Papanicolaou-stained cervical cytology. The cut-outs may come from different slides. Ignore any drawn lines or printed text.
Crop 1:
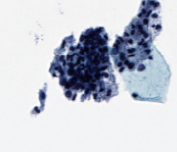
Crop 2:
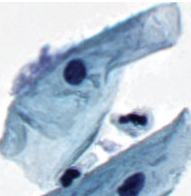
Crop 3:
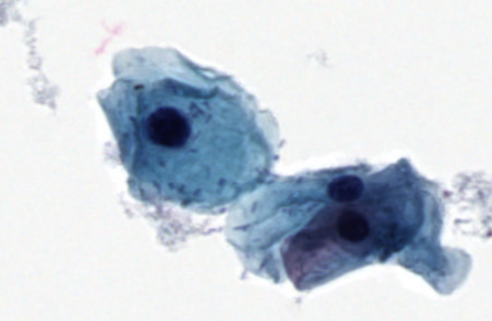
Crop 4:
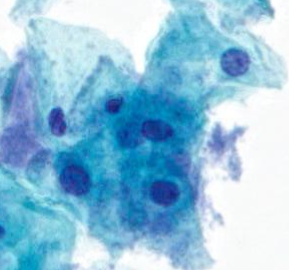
Crop 1: neutrophil(s)
Crop 2: intermediate squamous cell(s)
Crop 3: intermediate squamous cell(s)
Crop 4: shift in flora suggestive of bacterial vaginosis